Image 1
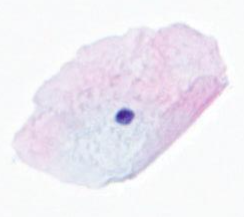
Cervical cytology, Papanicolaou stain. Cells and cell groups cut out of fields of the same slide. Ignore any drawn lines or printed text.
Interpretation: superficial squamous cell(s).
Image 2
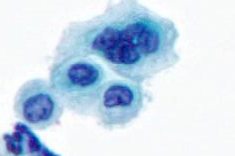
This shows HSIL.
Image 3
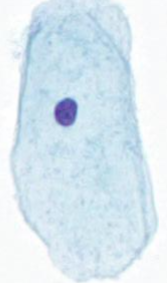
Read as intermediate squamous cell(s).